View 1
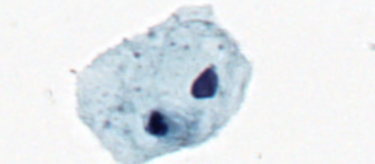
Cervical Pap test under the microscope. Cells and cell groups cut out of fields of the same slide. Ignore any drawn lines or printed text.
Finding: intermediate squamous cell(s)
Category: normal cellular component
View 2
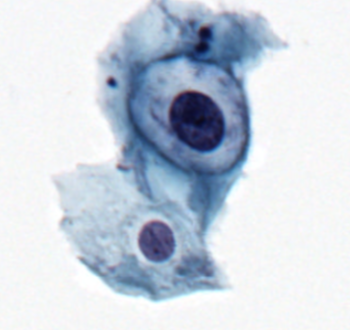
Finding: low-grade squamous intraepithelial lesion (LSIL)
Category: epithelial cell abnormality, squamous
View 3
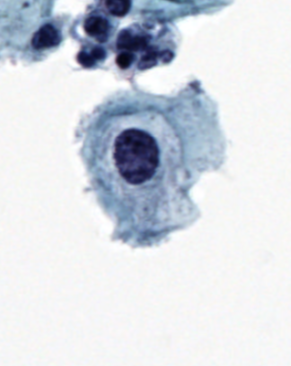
Finding: atypical squamous cells of undetermined significance (ASC-US)
Category: epithelial cell abnormality, squamous
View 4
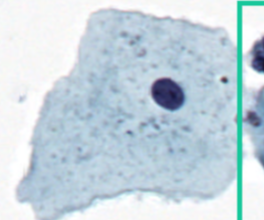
Finding: intermediate squamous cell(s)
Category: normal cellular component